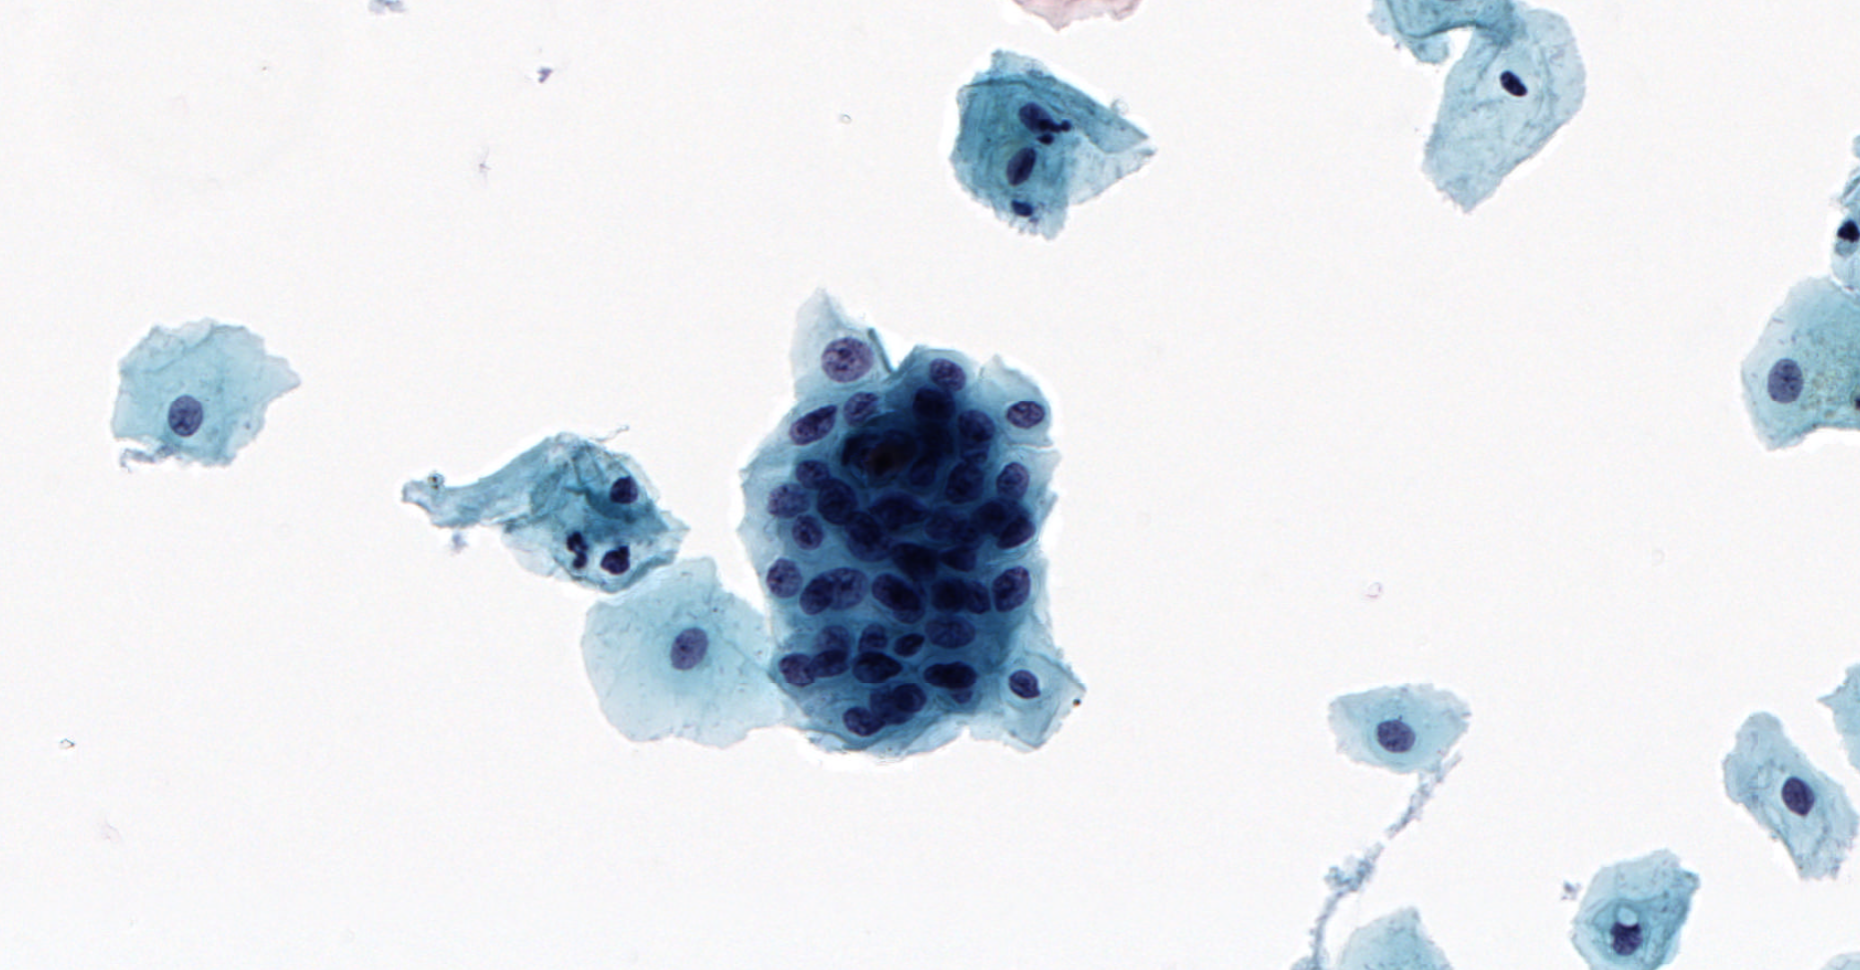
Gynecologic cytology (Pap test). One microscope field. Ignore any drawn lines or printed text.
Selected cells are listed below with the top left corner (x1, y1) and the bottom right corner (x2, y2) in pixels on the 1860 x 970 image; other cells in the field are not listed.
- x1=72, y1=278, x2=441, y2=534: intermediate squamous cell(s)
- x1=863, y1=0, x2=1211, y2=265: intermediate squamous cell(s)
- x1=1257, y1=628, x2=1532, y2=825: parabasal cell(s)
- x1=1307, y1=0, x2=1602, y2=230: superficial squamous cell(s)
- x1=1657, y1=674, x2=1860, y2=925: intermediate squamous cell(s)
- x1=1687, y1=254, x2=1860, y2=484: intermediate squamous cell(s)